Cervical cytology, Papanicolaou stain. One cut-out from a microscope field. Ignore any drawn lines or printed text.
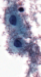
This shows squamous metaplasia.